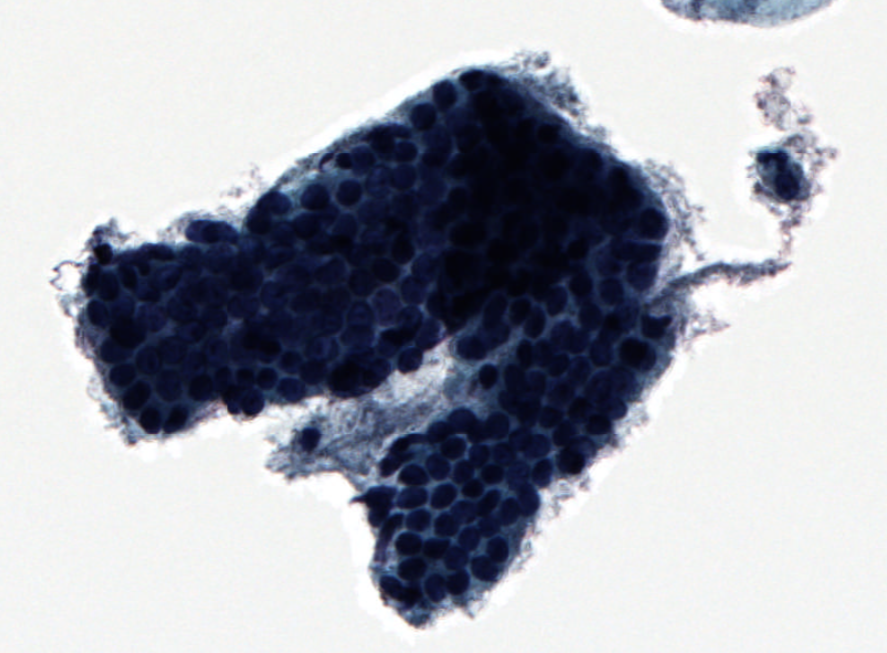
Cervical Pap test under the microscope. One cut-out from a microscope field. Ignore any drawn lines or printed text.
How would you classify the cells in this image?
The finding here is atypical glandular cells, favor neoplastic (AGC-FN).